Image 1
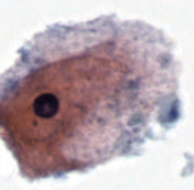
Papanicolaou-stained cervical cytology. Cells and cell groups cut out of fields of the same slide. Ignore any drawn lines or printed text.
Finding: Gardnerella vaginalis
Category: organism
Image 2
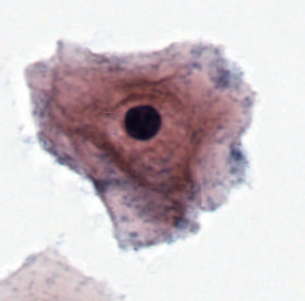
Finding: Gardnerella vaginalis
Category: organism